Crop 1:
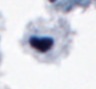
Cervical cytology, Papanicolaou stain.
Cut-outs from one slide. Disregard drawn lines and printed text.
Finding: neutrophil(s)
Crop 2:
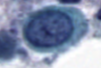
Finding: parabasal cell(s)
Category: normal cellular component
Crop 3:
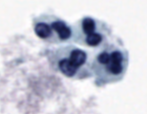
Finding: neutrophil(s)
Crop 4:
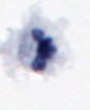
Finding: neutrophil(s)
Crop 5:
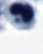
Finding: neutrophil(s)
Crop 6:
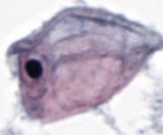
Finding: superficial squamous cell(s)
Category: normal cellular component